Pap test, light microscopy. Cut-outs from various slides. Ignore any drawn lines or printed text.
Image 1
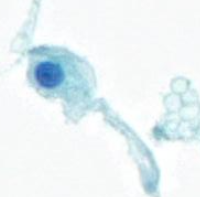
Interpretation: squamous metaplasia.
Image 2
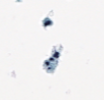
Read as neutrophil(s).